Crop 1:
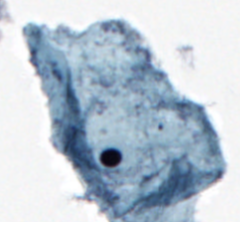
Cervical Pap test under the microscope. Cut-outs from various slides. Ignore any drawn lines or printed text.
Intermediate squamous cell(s). Category: normal cellular component.
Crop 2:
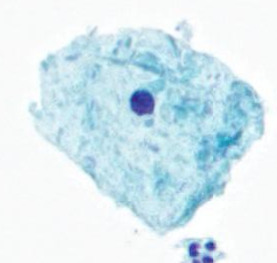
This shows superficial squamous cell(s).
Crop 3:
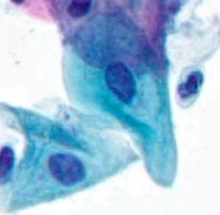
Squamous metaplasia.
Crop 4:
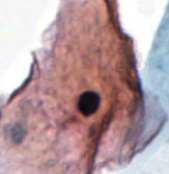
Seen here: superficial squamous cell(s) (category: normal cellular component).
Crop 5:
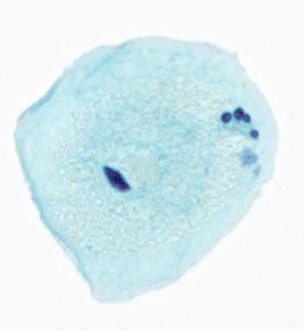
Seen here: superficial squamous cell(s) (category: normal cellular component).
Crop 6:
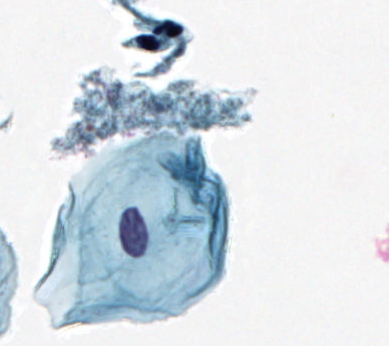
Intermediate squamous cell(s). Category: normal cellular component.
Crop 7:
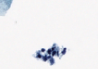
Neutrophil(s).
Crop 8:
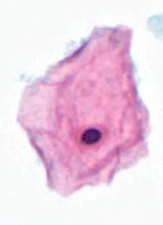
Read as superficial squamous cell(s).